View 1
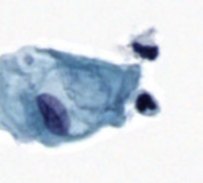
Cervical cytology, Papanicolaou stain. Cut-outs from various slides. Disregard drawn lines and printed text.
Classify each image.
Seen here: intermediate squamous cell(s) (category: normal cellular component).
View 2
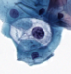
Read as LSIL.
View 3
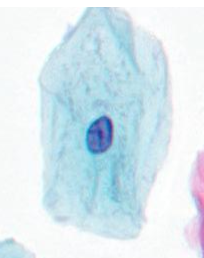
Intermediate squamous cell(s).